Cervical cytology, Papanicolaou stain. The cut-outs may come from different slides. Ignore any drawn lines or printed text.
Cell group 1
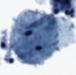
Finding: Gardnerella vaginalis (shift in flora suggestive of bacterial vaginosis)
Category: organism
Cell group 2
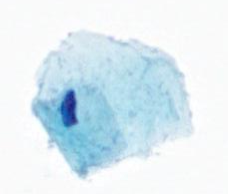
Finding: intermediate squamous cell(s)
Category: normal cellular component
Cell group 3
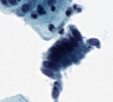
Finding: endocervical cell(s)
Category: normal cellular component
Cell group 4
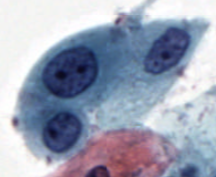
Finding: squamous metaplasia
Category: non-neoplastic finding